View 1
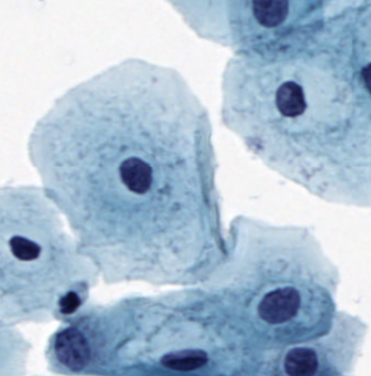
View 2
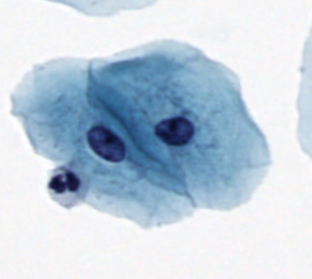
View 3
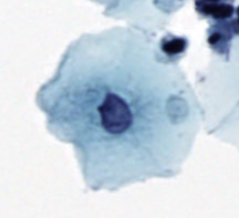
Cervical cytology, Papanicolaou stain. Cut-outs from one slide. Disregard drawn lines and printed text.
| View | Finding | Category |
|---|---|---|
| 1 | intermediate squamous cell(s) | normal cellular component |
| 2 | intermediate squamous cell(s) | normal cellular component |
| 3 | intermediate squamous cell(s) | normal cellular component |